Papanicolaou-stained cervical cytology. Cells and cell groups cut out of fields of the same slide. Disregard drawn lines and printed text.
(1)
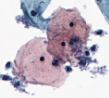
This shows superficial squamous cell(s).
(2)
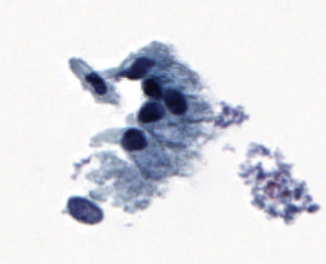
This shows endocervical glandular cell(s).
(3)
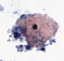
The finding here is superficial squamous cell(s).
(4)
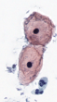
Read as superficial squamous cell(s).
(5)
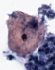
This shows superficial squamous cell(s).
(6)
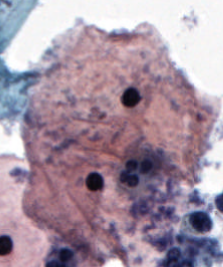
Read as superficial squamous cell(s).
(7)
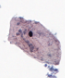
Superficial squamous cell(s).
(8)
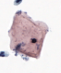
Interpretation: superficial squamous cell(s).